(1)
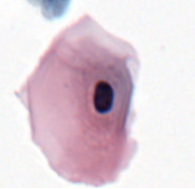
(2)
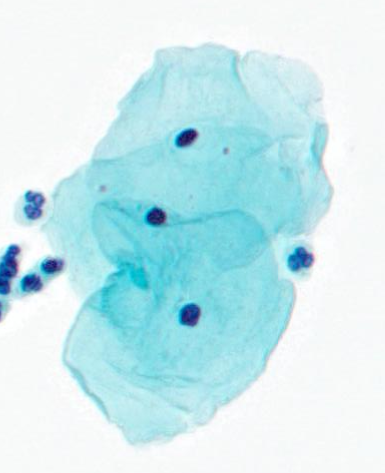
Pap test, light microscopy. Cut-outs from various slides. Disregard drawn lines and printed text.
Image 1: ASC-US
Image 2: superficial squamous cell(s)